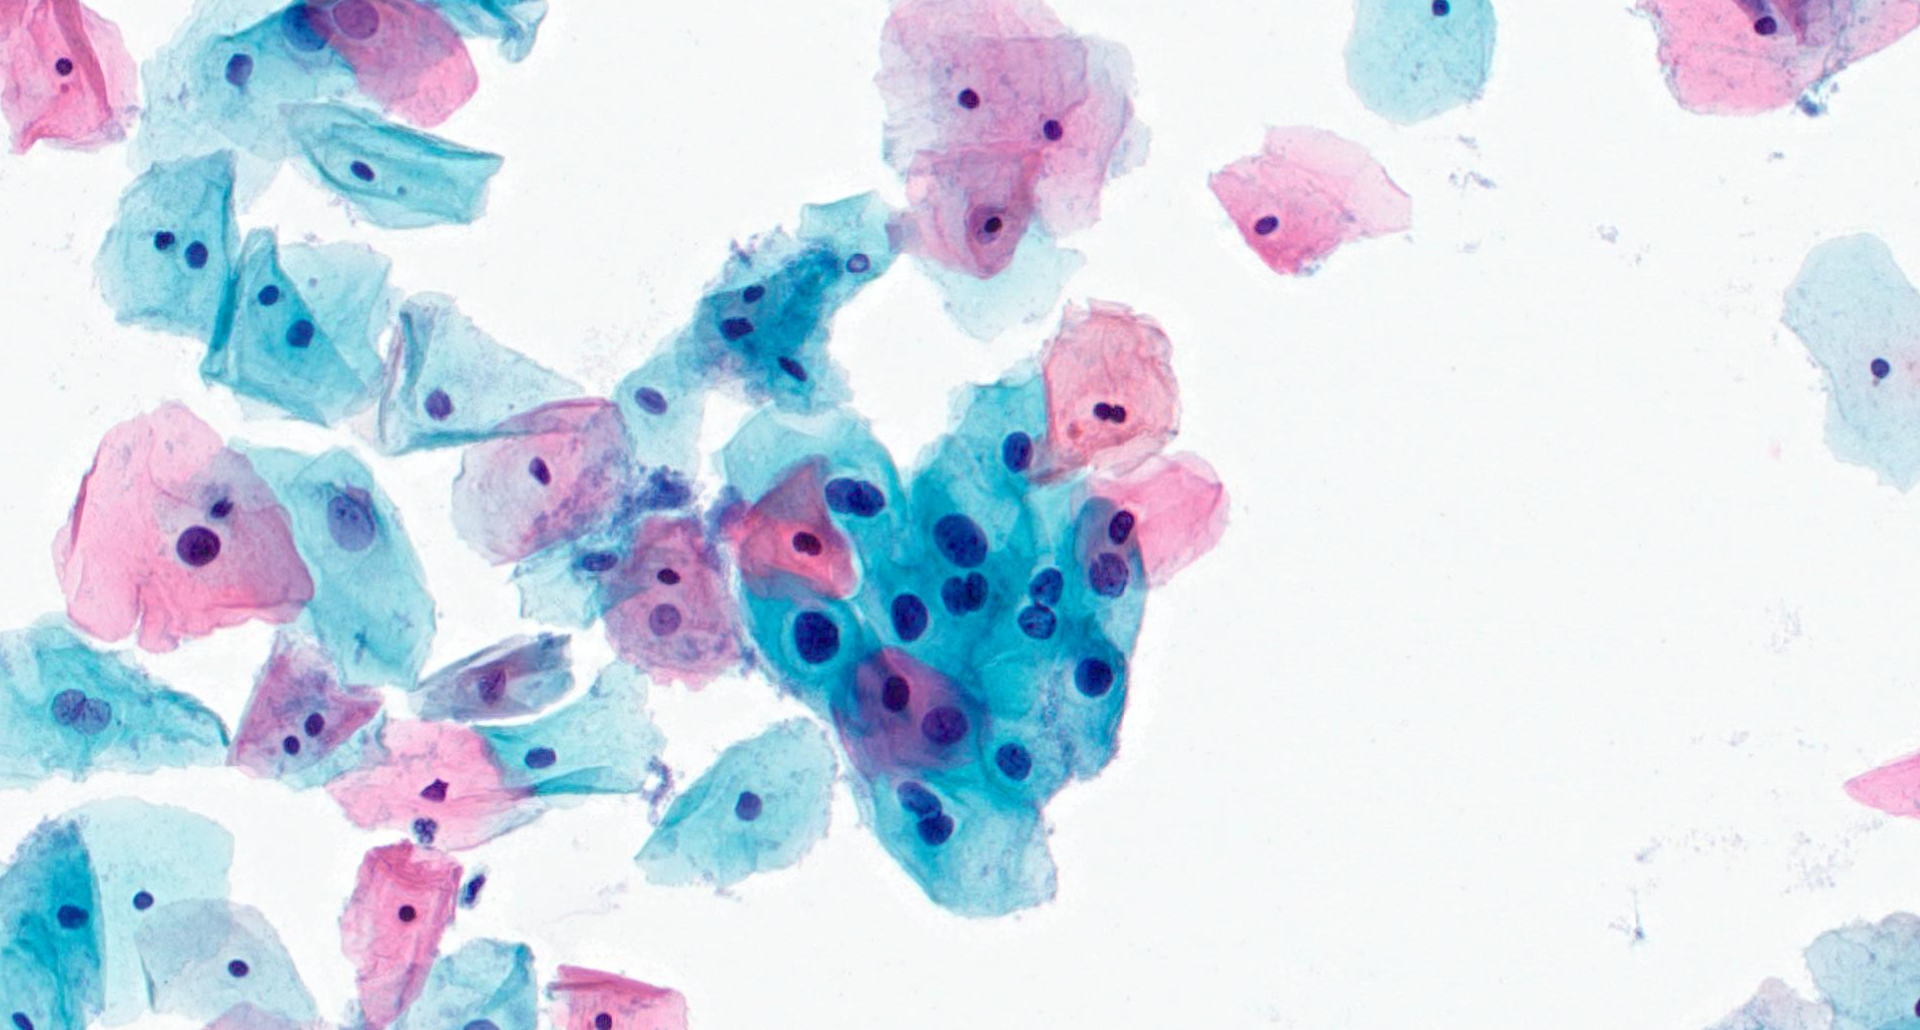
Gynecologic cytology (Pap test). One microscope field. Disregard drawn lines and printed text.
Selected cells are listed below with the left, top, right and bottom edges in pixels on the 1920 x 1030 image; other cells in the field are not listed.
- left=20, top=376, right=465, bottom=699: superficial squamous cell(s)
- left=262, top=85, right=526, bottom=257: superficial squamous cell(s)
- left=686, top=372, right=1196, bottom=924: ASC-US
- left=859, top=0, right=1159, bottom=347: superficial squamous cell(s)
- left=1178, top=92, right=1444, bottom=295: superficial squamous cell(s)